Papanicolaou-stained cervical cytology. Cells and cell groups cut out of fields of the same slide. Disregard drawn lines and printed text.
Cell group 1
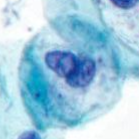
Seen here: atypical squamous cells of undetermined significance (ASC-US) (category: epithelial cell abnormality, squamous).
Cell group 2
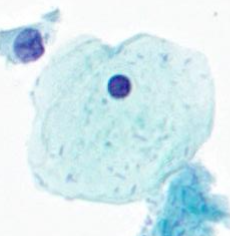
This shows superficial squamous cell(s).